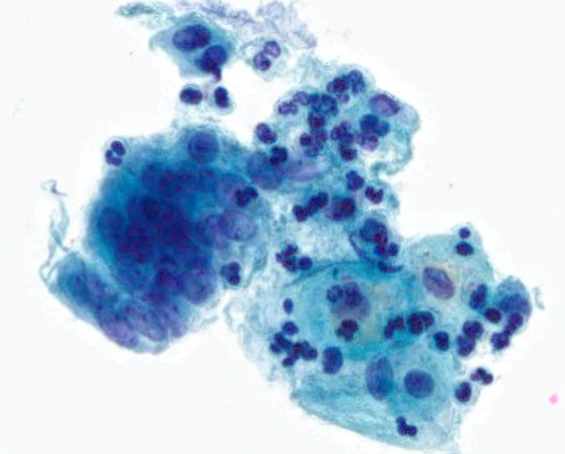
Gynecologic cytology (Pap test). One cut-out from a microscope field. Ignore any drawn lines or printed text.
Atypical endocervical cells, favor neoplastic. Category: epithelial cell abnormality, glandular.